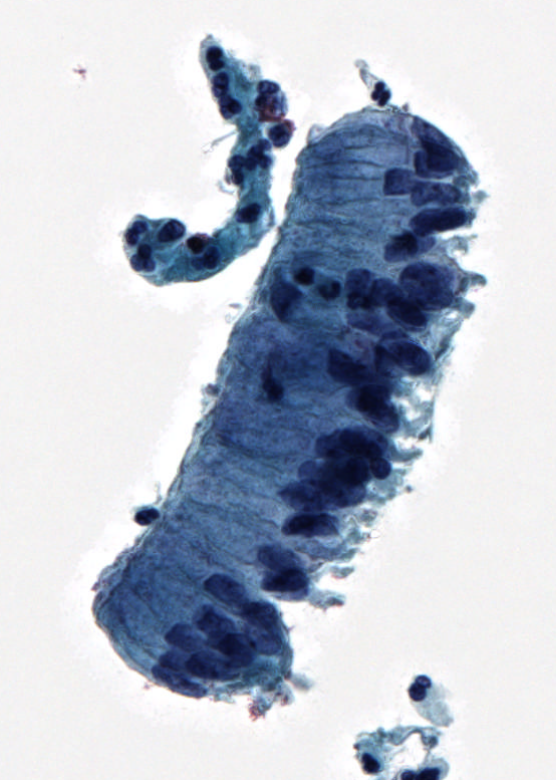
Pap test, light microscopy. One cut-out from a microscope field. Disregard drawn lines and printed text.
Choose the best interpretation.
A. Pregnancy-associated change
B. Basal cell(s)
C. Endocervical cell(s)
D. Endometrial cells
C. Endocervical cell(s)